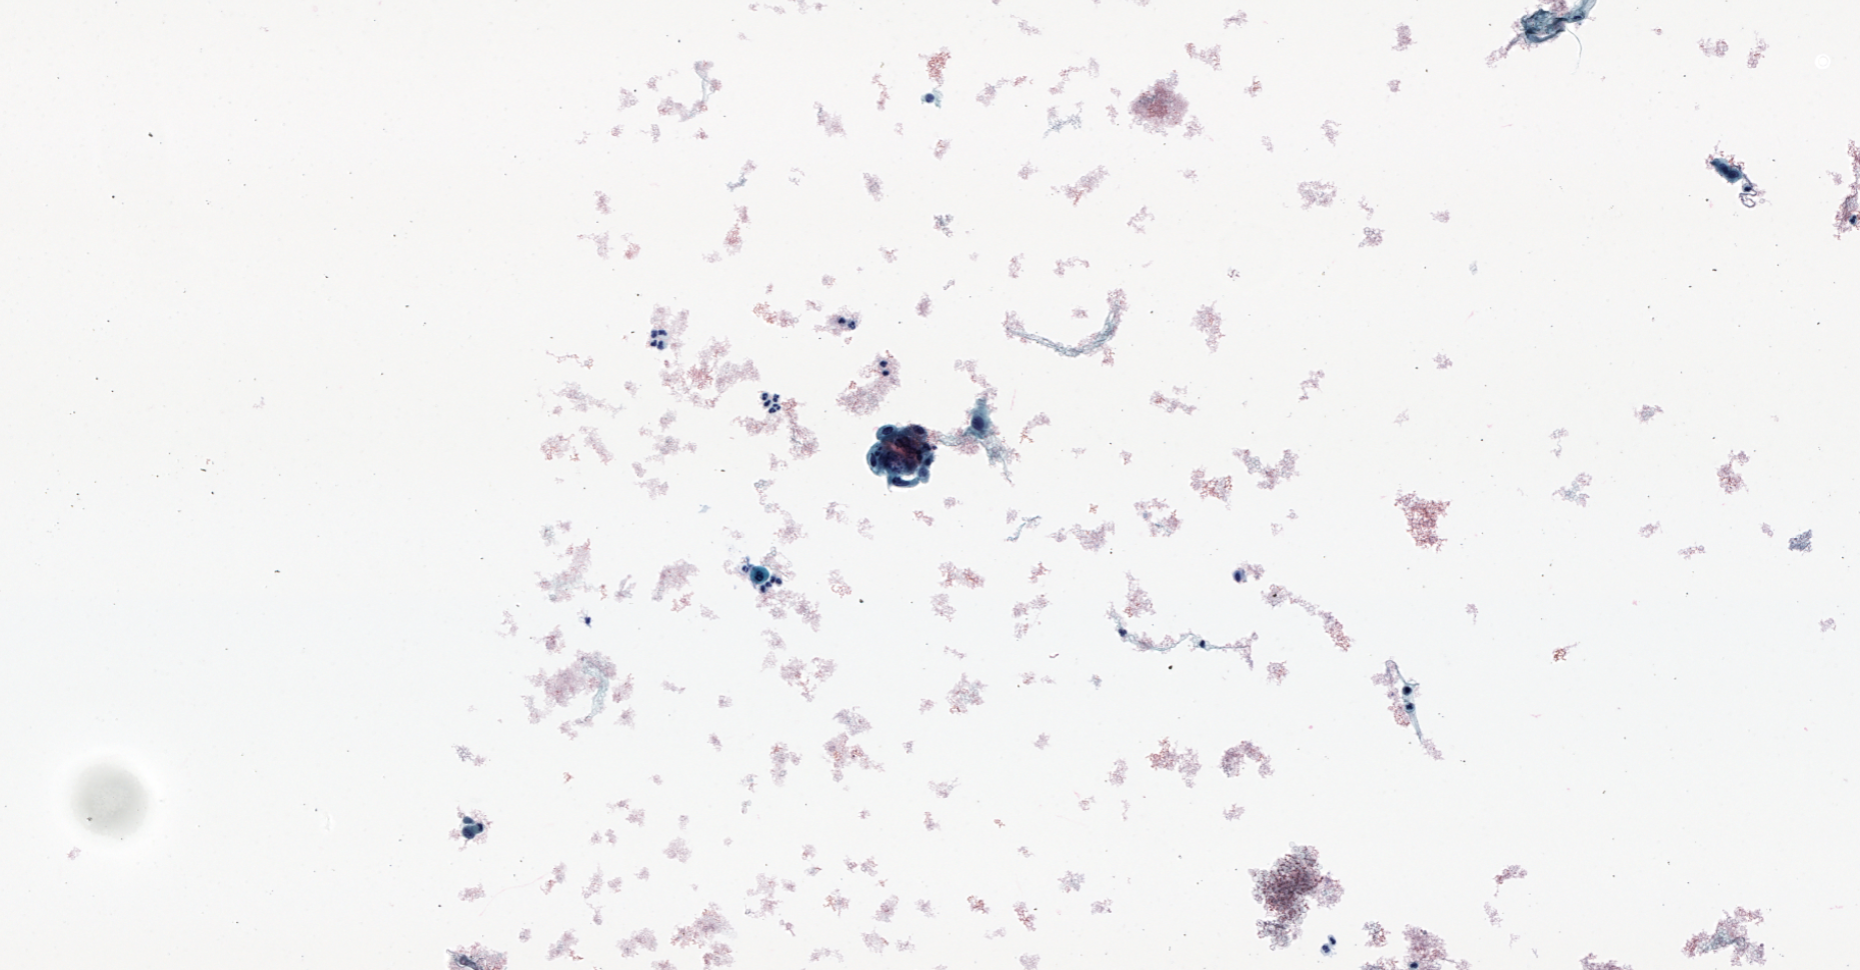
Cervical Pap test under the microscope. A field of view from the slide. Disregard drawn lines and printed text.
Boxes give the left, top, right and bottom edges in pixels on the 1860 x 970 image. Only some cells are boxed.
- left=1681, top=147, right=1748, bottom=195: ASC-H